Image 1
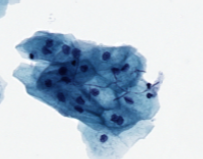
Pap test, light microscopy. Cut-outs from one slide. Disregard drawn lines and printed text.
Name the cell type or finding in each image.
Read as Candida spp.
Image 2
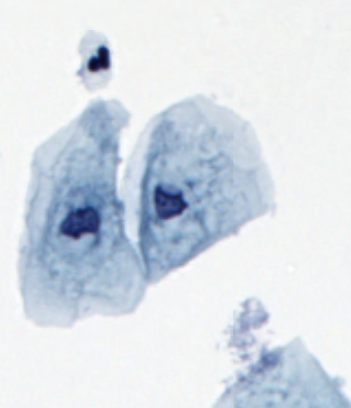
Intermediate squamous cell(s). Category: normal cellular component.
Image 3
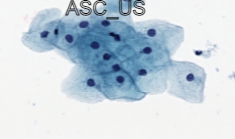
Interpretation: intermediate squamous cell(s).
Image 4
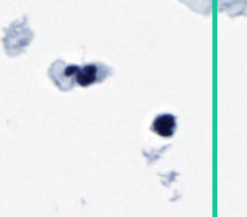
The finding here is polymorphonuclear neutrophil(s).
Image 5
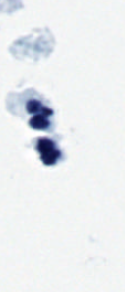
Interpretation: polymorphonuclear neutrophil(s).
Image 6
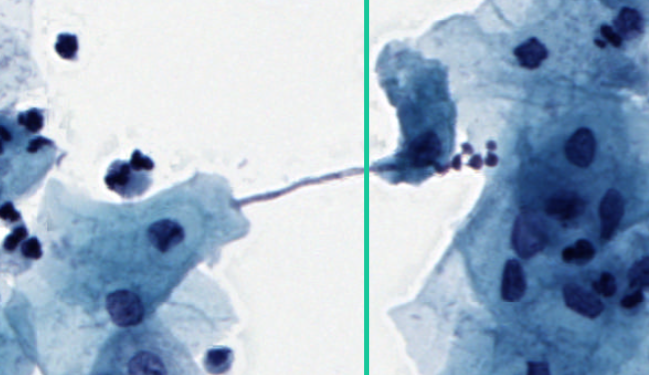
Read as Candida spp.
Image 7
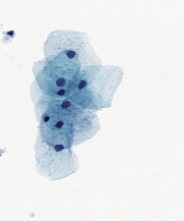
Intermediate squamous cell(s).
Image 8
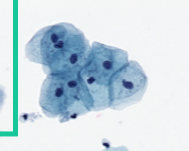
This shows intermediate squamous cell(s).